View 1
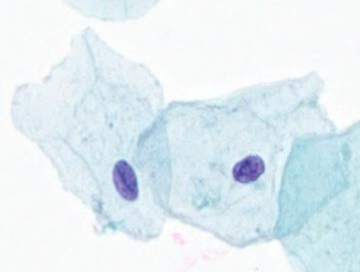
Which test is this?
Pap test, light microscopy.
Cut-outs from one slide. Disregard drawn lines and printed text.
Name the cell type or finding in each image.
Intermediate squamous cell(s).
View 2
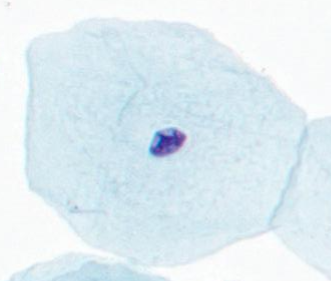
The finding here is intermediate squamous cell(s).
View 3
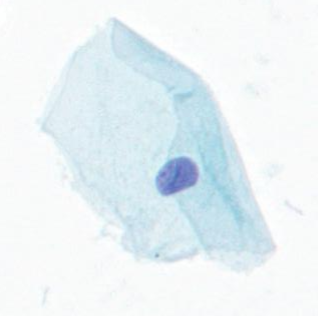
This shows intermediate squamous cell(s).
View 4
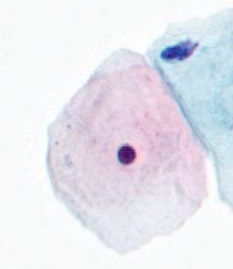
Superficial squamous cell(s).